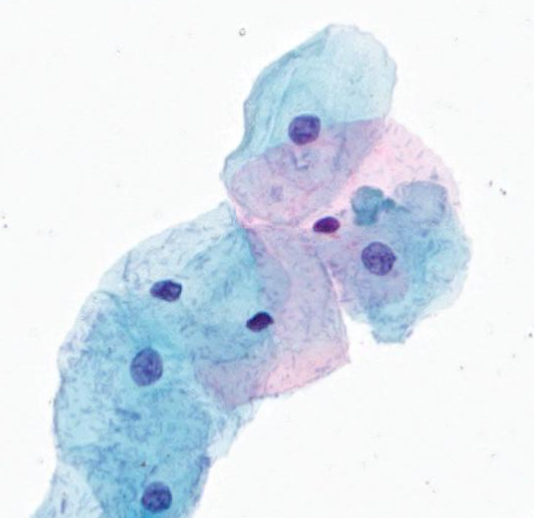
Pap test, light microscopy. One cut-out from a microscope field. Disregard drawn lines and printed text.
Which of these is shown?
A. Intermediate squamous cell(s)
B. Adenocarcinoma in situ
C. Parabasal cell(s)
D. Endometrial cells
A. Intermediate squamous cell(s)